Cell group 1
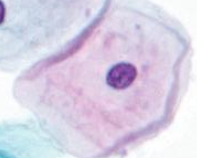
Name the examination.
Cervical cytology, Papanicolaou stain.
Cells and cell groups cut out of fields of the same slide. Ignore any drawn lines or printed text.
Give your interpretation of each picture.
This shows superficial squamous cell(s).
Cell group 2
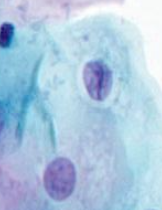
Seen here: intermediate squamous cell(s) (category: normal cellular component).
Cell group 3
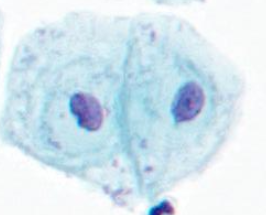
Seen here: Gardnerella vaginalis (category: organism).
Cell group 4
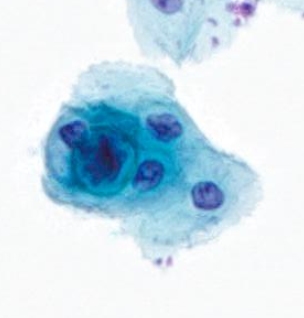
Interpretation: low-grade squamous intraepithelial lesion (LSIL).
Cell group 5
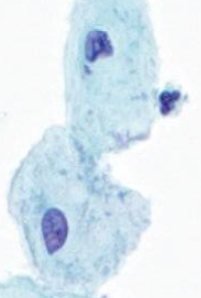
The finding here is Gardnerella vaginalis.